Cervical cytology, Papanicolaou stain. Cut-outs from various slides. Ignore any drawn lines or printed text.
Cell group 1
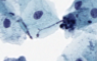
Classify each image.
The finding here is fungal organisms morphologically consistent with Candida spp.
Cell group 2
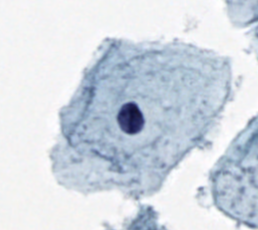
Superficial squamous cell(s).
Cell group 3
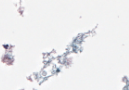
Read as fungal organisms morphologically consistent with Candida spp.
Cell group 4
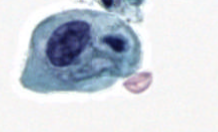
Squamous metaplasia. Category: non-neoplastic finding.
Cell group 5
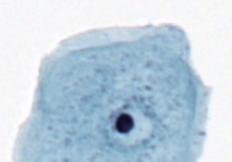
Interpretation: superficial squamous cell(s).
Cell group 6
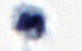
This shows polymorphonuclear neutrophil(s).
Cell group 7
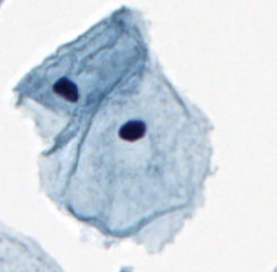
Interpretation: superficial squamous cell(s).
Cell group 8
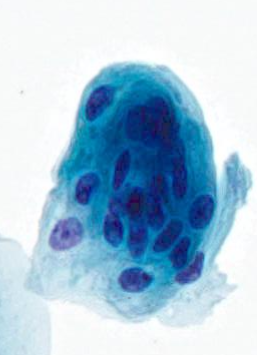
The finding here is low-grade squamous intraepithelial lesion (LSIL).